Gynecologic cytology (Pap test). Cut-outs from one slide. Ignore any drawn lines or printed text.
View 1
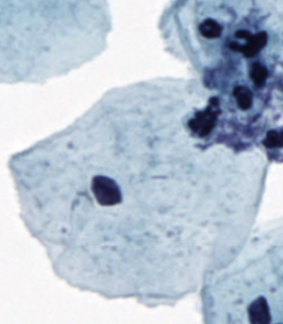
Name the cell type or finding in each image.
Read as superficial squamous cell(s).
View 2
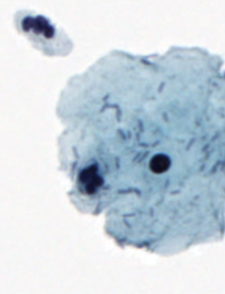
Interpretation: superficial squamous cell(s).
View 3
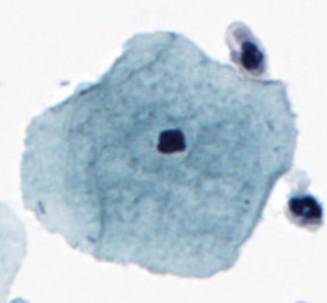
Superficial squamous cell(s). Category: normal cellular component.
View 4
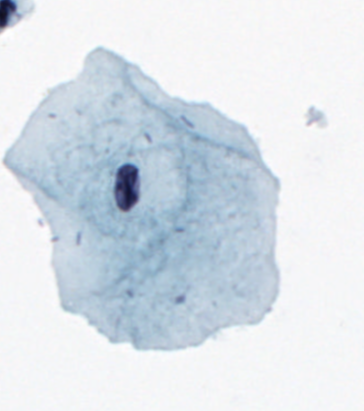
Seen here: intermediate squamous cell(s) (category: normal cellular component).
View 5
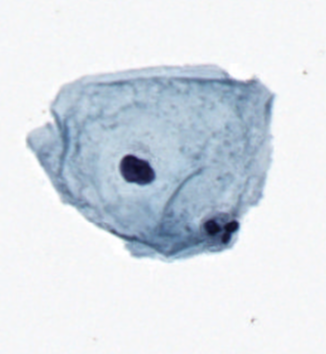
This shows intermediate squamous cell(s).